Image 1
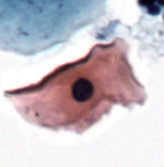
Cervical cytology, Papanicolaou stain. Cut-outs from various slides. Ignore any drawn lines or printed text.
Finding: superficial squamous cell(s)
Category: normal cellular component
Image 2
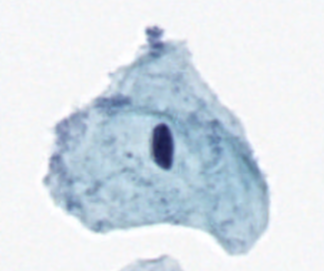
Finding: superficial squamous cell(s)
Category: normal cellular component
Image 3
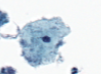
Finding: shift in flora suggestive of bacterial vaginosis
Category: organism